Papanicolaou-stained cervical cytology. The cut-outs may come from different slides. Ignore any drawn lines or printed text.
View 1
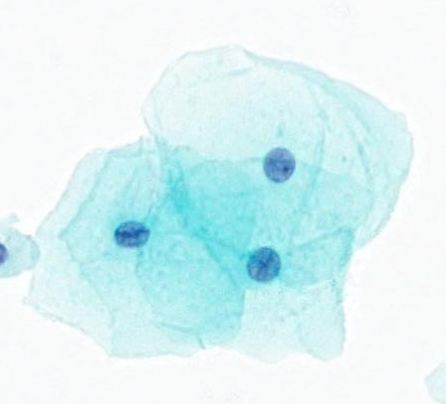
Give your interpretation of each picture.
Seen here: intermediate squamous cell(s) (category: normal cellular component).
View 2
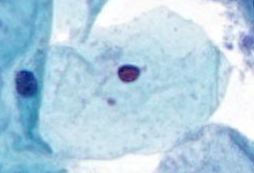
Seen here: superficial squamous cell(s) (category: normal cellular component).